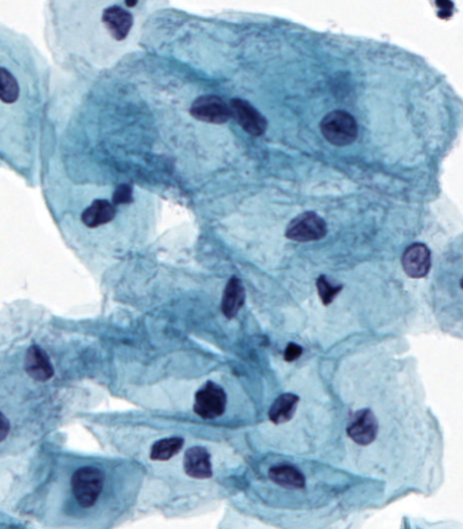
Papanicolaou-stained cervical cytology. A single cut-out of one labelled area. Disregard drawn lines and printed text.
This shows intermediate squamous cell(s).